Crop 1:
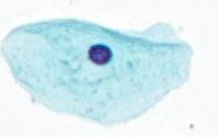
Pap test, light microscopy.
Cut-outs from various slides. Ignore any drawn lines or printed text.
{"finding": "superficial squamous cell(s)", "category": "normal cellular component"}
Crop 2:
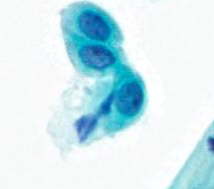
{"finding": "squamous metaplasia", "category": "non-neoplastic finding"}
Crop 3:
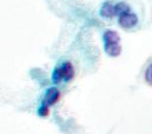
{"finding": "neutrophil(s)"}
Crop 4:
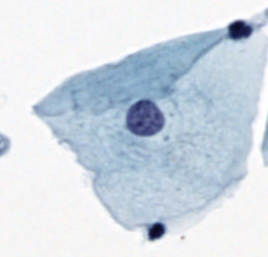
{"finding": "intermediate squamous cell(s)", "category": "normal cellular component"}
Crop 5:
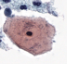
{"finding": "superficial squamous cell(s)", "category": "normal cellular component"}
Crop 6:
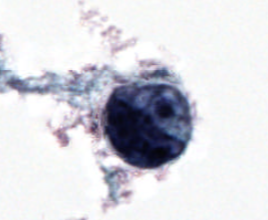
{"finding": "endocervical adenocarcinoma", "category": "epithelial cell abnormality, glandular"}